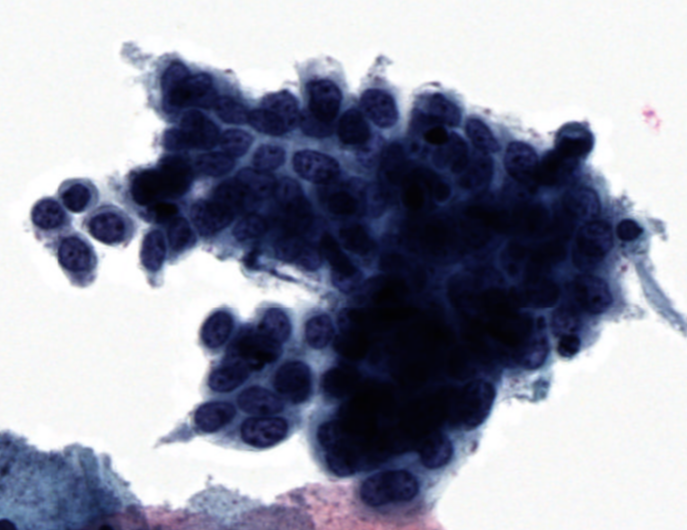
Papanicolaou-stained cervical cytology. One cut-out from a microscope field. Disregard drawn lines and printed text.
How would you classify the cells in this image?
HSIL.